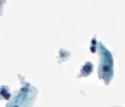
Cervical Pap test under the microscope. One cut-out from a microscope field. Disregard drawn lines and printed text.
{"finding": "Trichomonas vaginalis", "category": "organism"}